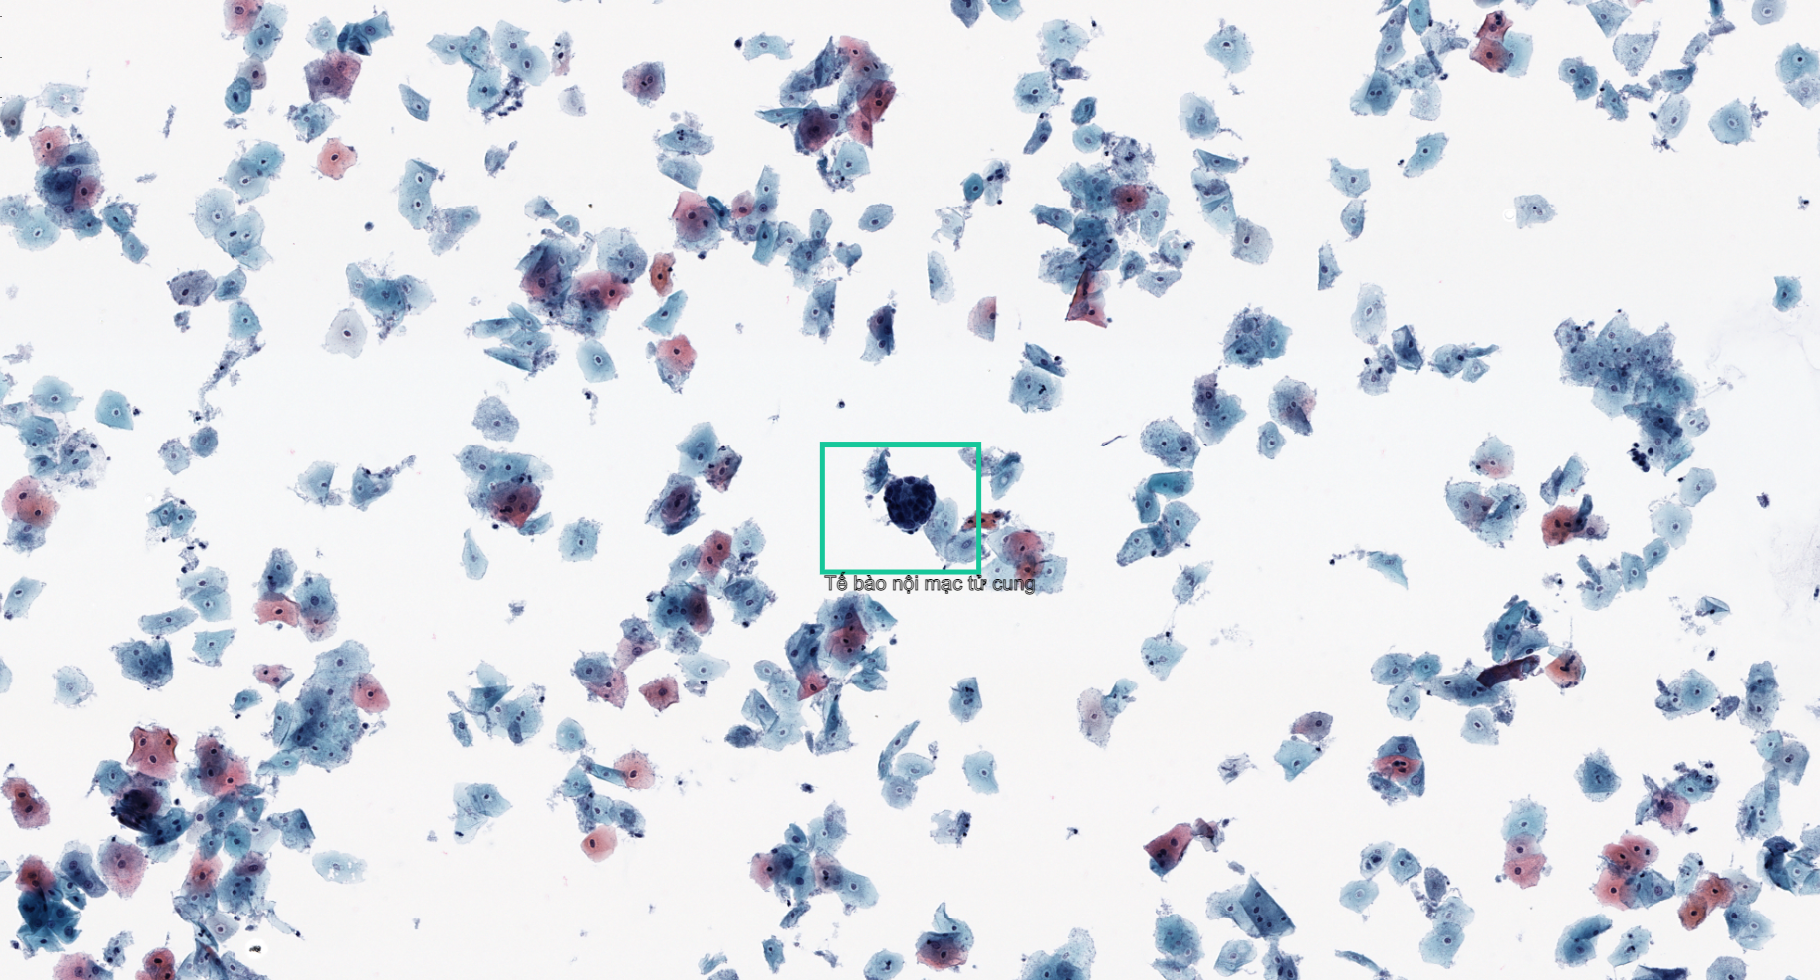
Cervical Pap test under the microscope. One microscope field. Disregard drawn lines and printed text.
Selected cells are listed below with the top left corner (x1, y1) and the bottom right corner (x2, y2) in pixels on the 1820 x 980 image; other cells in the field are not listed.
Squamous cell(s) with a perinuclear halo at x1=64, y1=372, x2=169, y2=453
Squamous cell(s) with a perinuclear halo at x1=314, y1=443, x2=431, y2=536
Squamous cell(s) with a perinuclear halo at x1=345, y1=131, x2=483, y2=266
Endometrial cells at x1=822, y1=445, x2=979, y2=572
Squamous cell(s) with a perinuclear halo at x1=928, y1=723, x2=1038, y2=826